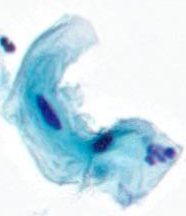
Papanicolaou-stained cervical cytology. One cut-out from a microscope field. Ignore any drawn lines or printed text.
The finding here is superficial squamous cell(s).